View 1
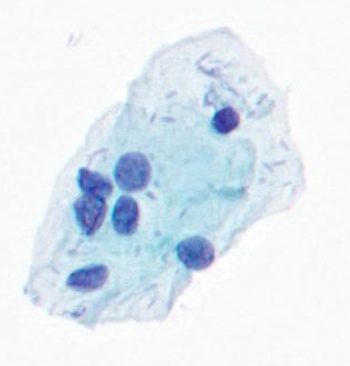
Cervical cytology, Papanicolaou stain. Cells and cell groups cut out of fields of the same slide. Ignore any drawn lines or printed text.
Intermediate squamous cell(s).
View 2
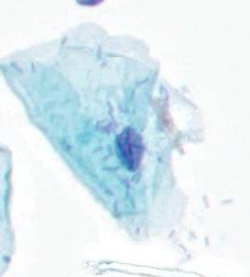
Intermediate squamous cell(s).
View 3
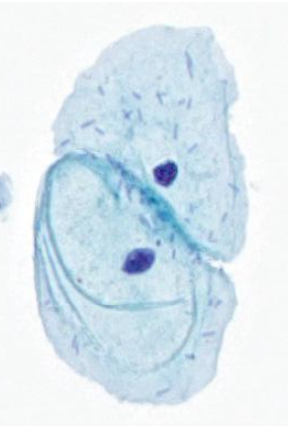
Interpretation: intermediate squamous cell(s).
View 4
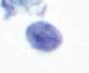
The finding here is lymphocyte(s).
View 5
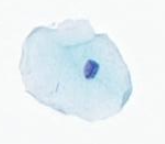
Read as intermediate squamous cell(s).
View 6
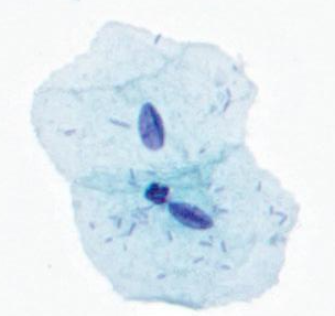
Intermediate squamous cell(s).